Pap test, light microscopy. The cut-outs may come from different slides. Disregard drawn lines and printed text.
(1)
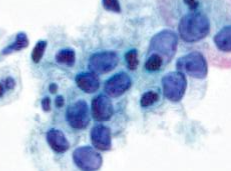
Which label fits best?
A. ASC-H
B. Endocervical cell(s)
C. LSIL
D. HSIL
D. HSIL
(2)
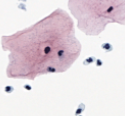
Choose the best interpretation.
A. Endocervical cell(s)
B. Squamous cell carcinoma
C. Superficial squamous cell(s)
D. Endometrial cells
C. Superficial squamous cell(s)
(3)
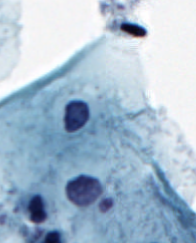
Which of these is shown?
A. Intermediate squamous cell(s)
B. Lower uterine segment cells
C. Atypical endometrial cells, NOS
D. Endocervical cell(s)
A. Intermediate squamous cell(s)